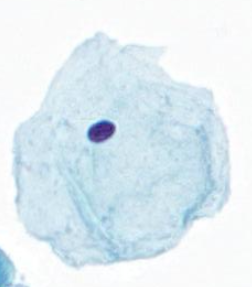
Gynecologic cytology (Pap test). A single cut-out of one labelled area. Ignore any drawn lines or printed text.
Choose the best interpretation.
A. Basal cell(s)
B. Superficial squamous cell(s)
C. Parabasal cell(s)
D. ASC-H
B. Superficial squamous cell(s)